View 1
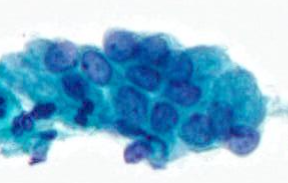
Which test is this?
Cervical cytology, Papanicolaou stain.
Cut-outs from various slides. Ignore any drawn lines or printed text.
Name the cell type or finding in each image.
Read as endocervical glandular cell(s).
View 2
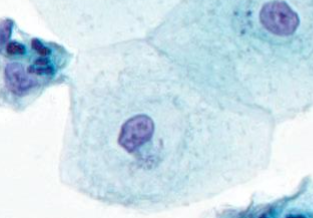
Intermediate squamous cell(s). Category: normal cellular component.
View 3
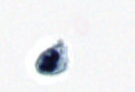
Polymorphonuclear neutrophil(s).
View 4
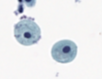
Interpretation: parabasal cell(s).
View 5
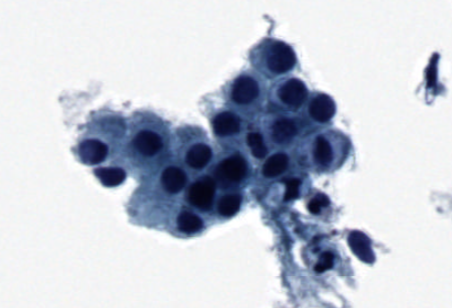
Squamous metaplasia.